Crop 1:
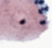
Gynecologic cytology (Pap test).
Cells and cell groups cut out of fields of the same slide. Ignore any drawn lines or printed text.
Superficial squamous cell(s).
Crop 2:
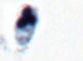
This shows polymorphonuclear neutrophil(s).
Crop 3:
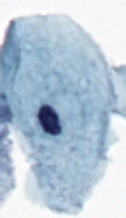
Interpretation: superficial squamous cell(s).
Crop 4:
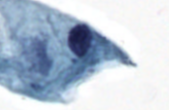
This shows intermediate squamous cell(s).
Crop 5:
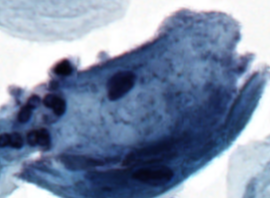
Seen here: superficial squamous cell(s) (category: normal cellular component).